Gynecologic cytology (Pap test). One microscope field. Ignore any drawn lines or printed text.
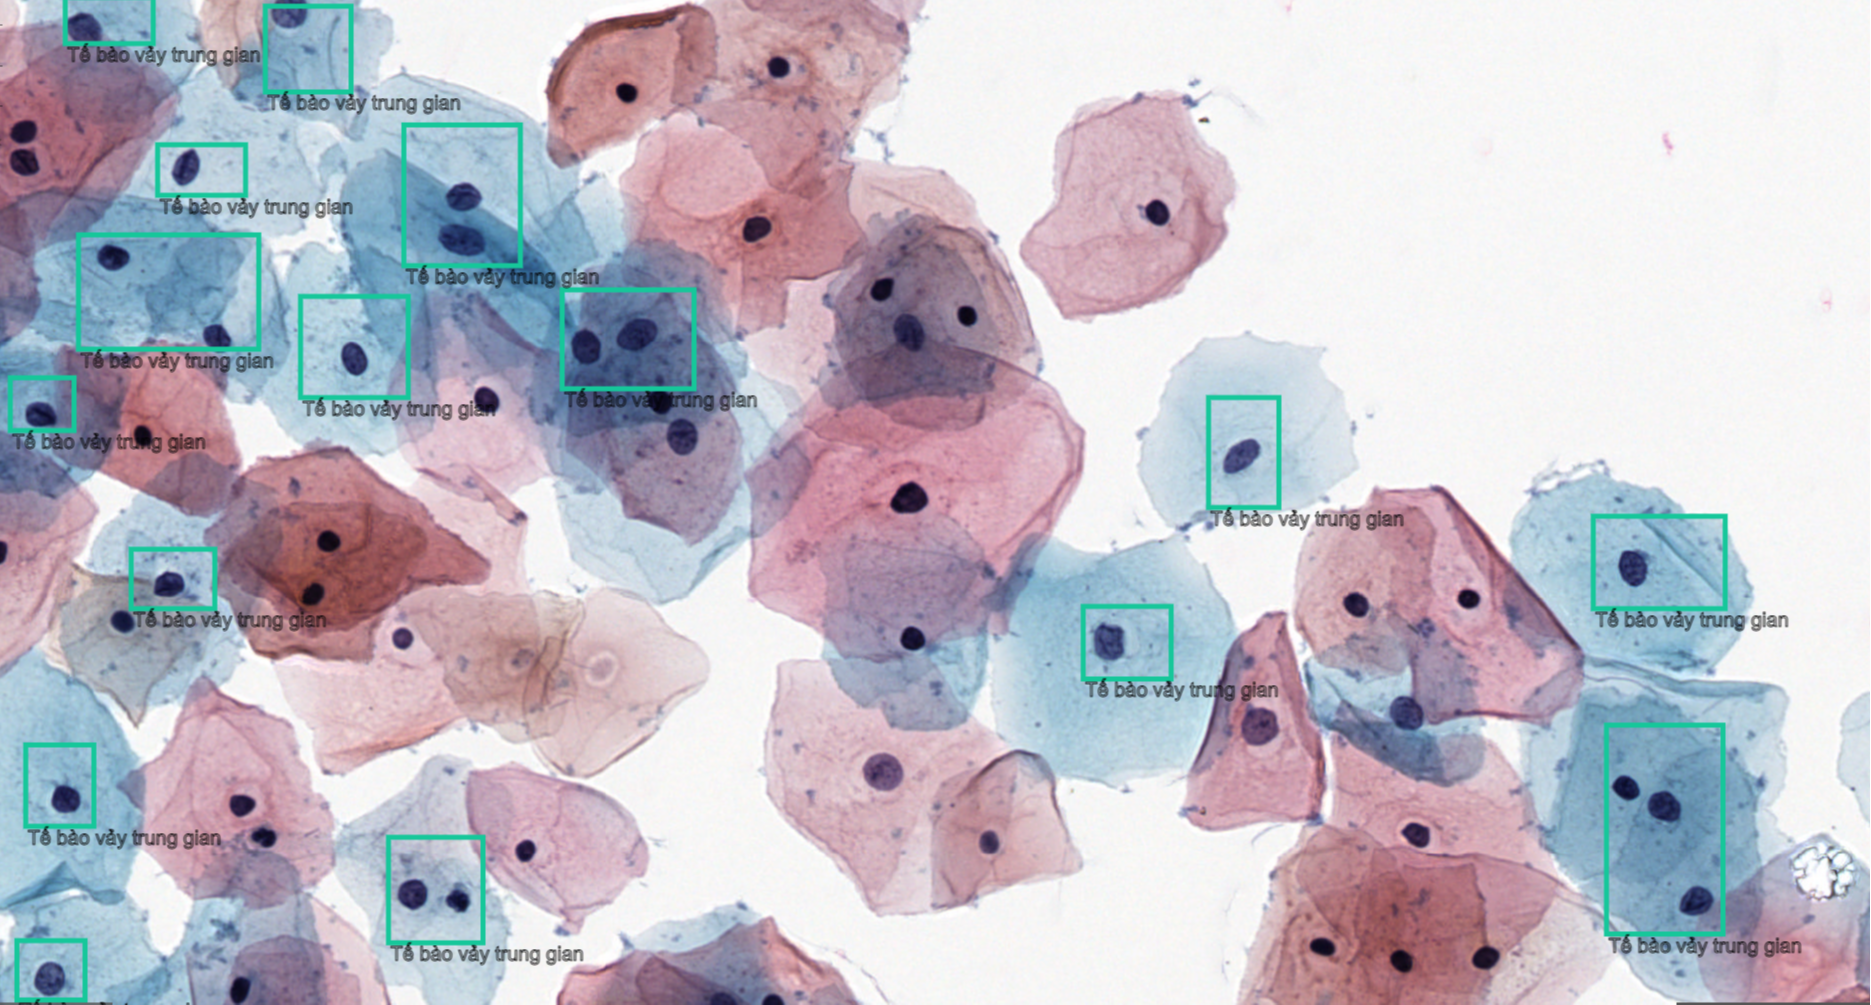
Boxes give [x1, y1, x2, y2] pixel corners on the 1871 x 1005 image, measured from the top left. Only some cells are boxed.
Superficial squamous cell(s) at [105, 666, 352, 926]
Intermediate squamous cell(s) at [224, 205, 475, 471]
Superficial squamous cell(s) at [453, 745, 664, 954]
Intermediate squamous cell(s) at [983, 495, 1277, 853]
Superficial squamous cell(s) at [1013, 48, 1275, 326]
Intermediate squamous cell(s) at [1099, 290, 1409, 567]
Intermediate squamous cell(s) at [1490, 429, 1783, 679]